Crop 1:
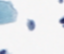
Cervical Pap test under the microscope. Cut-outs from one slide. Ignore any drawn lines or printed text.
The finding here is Trichomonas vaginalis.
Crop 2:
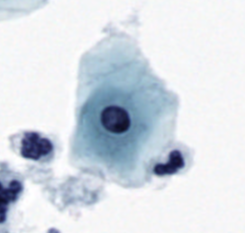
Superficial squamous cell(s). Category: normal cellular component.
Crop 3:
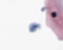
Trichomonas vaginalis.
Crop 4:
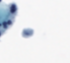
Read as Trichomonas vaginalis.
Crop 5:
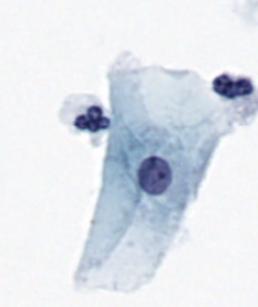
Seen here: intermediate squamous cell(s) (category: normal cellular component).